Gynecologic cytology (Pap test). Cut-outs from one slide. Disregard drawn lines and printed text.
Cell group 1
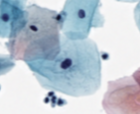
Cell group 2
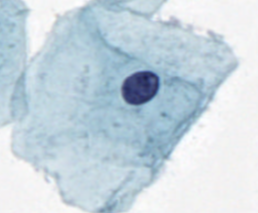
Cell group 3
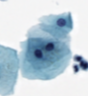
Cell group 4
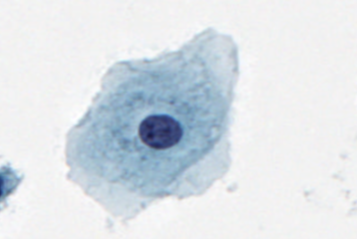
Cell group 1: intermediate squamous cell(s)
Cell group 2: intermediate squamous cell(s)
Cell group 3: intermediate squamous cell(s)
Cell group 4: intermediate squamous cell(s)